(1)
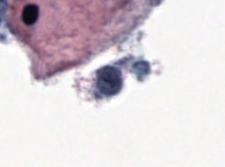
Cervical Pap test under the microscope.
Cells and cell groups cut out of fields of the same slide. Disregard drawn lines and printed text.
Seen here: Trichomonas vaginalis (category: organism).
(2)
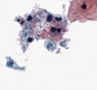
Read as Trichomonas vaginalis.
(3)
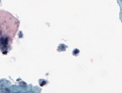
Seen here: Trichomonas vaginalis (category: organism).
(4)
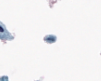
Seen here: Trichomonas vaginalis (category: organism).
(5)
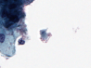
Interpretation: Trichomonas vaginalis.
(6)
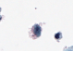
This shows Trichomonas vaginalis.